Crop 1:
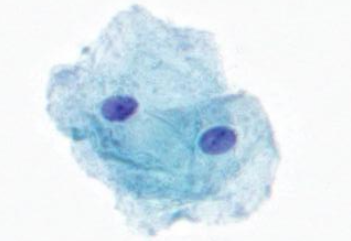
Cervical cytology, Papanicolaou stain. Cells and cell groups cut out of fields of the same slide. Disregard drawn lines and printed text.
Interpretation: intermediate squamous cell(s).
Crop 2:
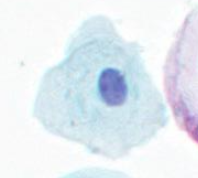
Atypical squamous cells of undetermined significance (ASC-US). Category: epithelial cell abnormality, squamous.
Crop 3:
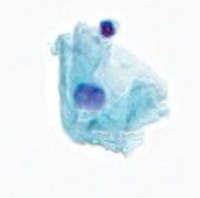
Seen here: atypical squamous cells of undetermined significance (ASC-US) (category: epithelial cell abnormality, squamous).
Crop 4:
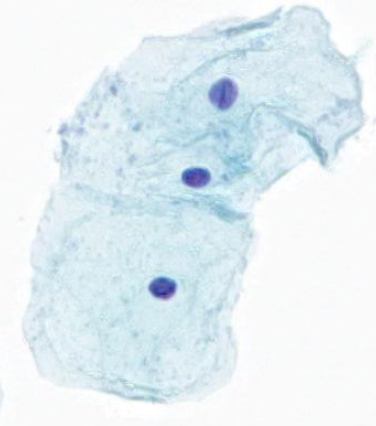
Superficial squamous cell(s).
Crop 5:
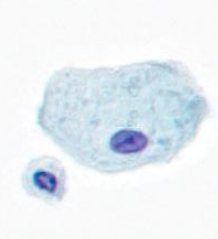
Interpretation: intermediate squamous cell(s).